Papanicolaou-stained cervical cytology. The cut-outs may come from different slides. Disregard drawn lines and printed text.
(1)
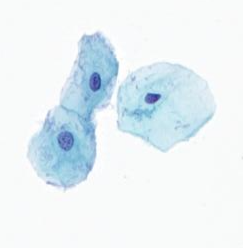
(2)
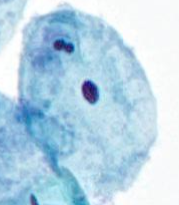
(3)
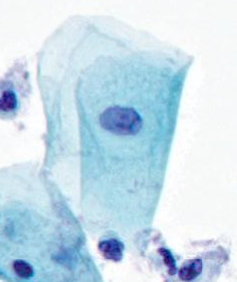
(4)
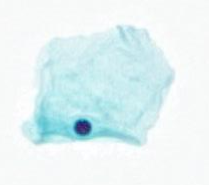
{"image_1": "intermediate squamous cell(s)", "image_2": "intermediate squamous cell(s)", "image_3": "intermediate squamous cell(s)", "image_4": "superficial squamous cell(s)"}